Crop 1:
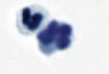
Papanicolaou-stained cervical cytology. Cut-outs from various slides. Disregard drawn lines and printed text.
{"finding": "neutrophil(s)"}
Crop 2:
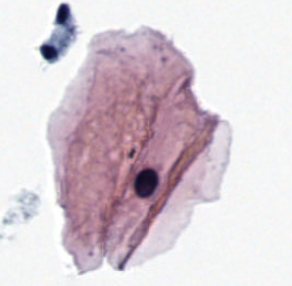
{"finding": "superficial squamous cell(s)", "category": "normal cellular component"}
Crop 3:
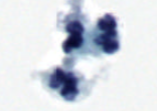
{"finding": "neutrophil(s)"}
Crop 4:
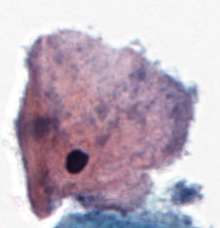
{"finding": "superficial squamous cell(s)", "category": "normal cellular component"}
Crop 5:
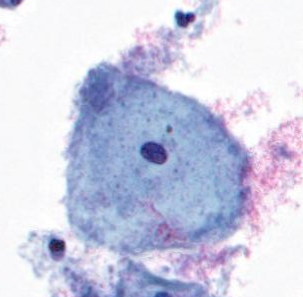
{"finding": "Gardnerella vaginalis", "category": "organism"}